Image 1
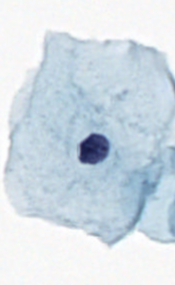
Cervical cytology, Papanicolaou stain.
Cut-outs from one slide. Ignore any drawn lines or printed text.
The finding here is intermediate squamous cell(s).
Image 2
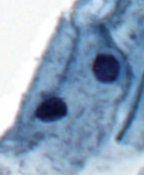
The finding here is intermediate squamous cell(s).
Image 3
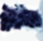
Read as polymorphonuclear neutrophil(s).